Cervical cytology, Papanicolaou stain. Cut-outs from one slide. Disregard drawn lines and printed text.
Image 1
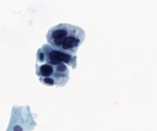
Interpretation: ASC-H.
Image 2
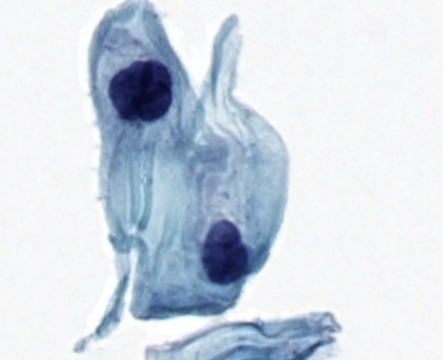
ASC-H.
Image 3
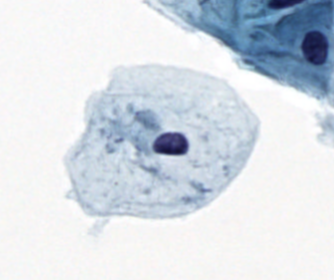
Seen here: intermediate squamous cell(s) (category: normal cellular component).